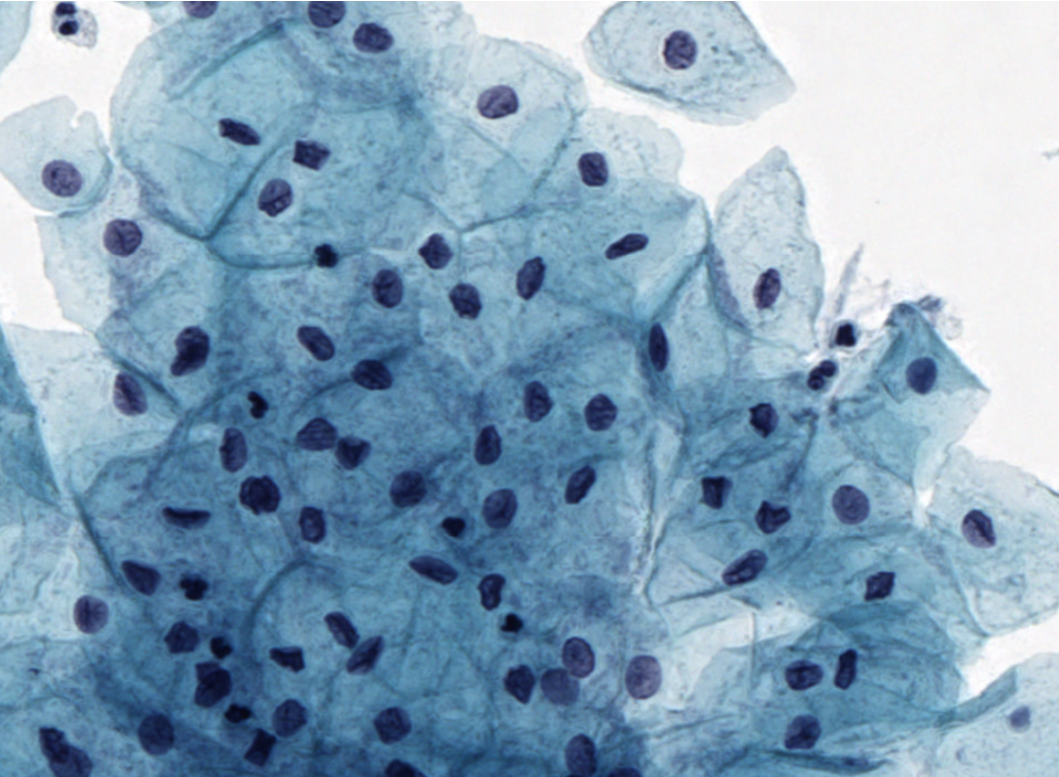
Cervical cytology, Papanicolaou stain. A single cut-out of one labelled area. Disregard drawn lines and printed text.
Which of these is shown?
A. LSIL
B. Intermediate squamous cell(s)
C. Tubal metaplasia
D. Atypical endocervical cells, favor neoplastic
B. Intermediate squamous cell(s)